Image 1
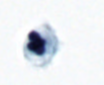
Cervical Pap test under the microscope.
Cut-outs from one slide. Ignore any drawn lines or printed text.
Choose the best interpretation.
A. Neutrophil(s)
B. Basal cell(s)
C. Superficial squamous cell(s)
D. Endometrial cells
A. Neutrophil(s)
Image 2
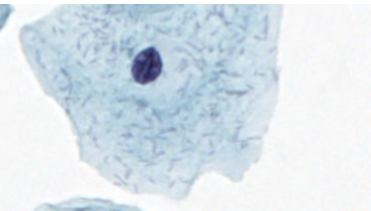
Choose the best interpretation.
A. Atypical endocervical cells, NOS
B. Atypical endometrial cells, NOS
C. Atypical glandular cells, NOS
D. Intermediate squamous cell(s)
D. Intermediate squamous cell(s)